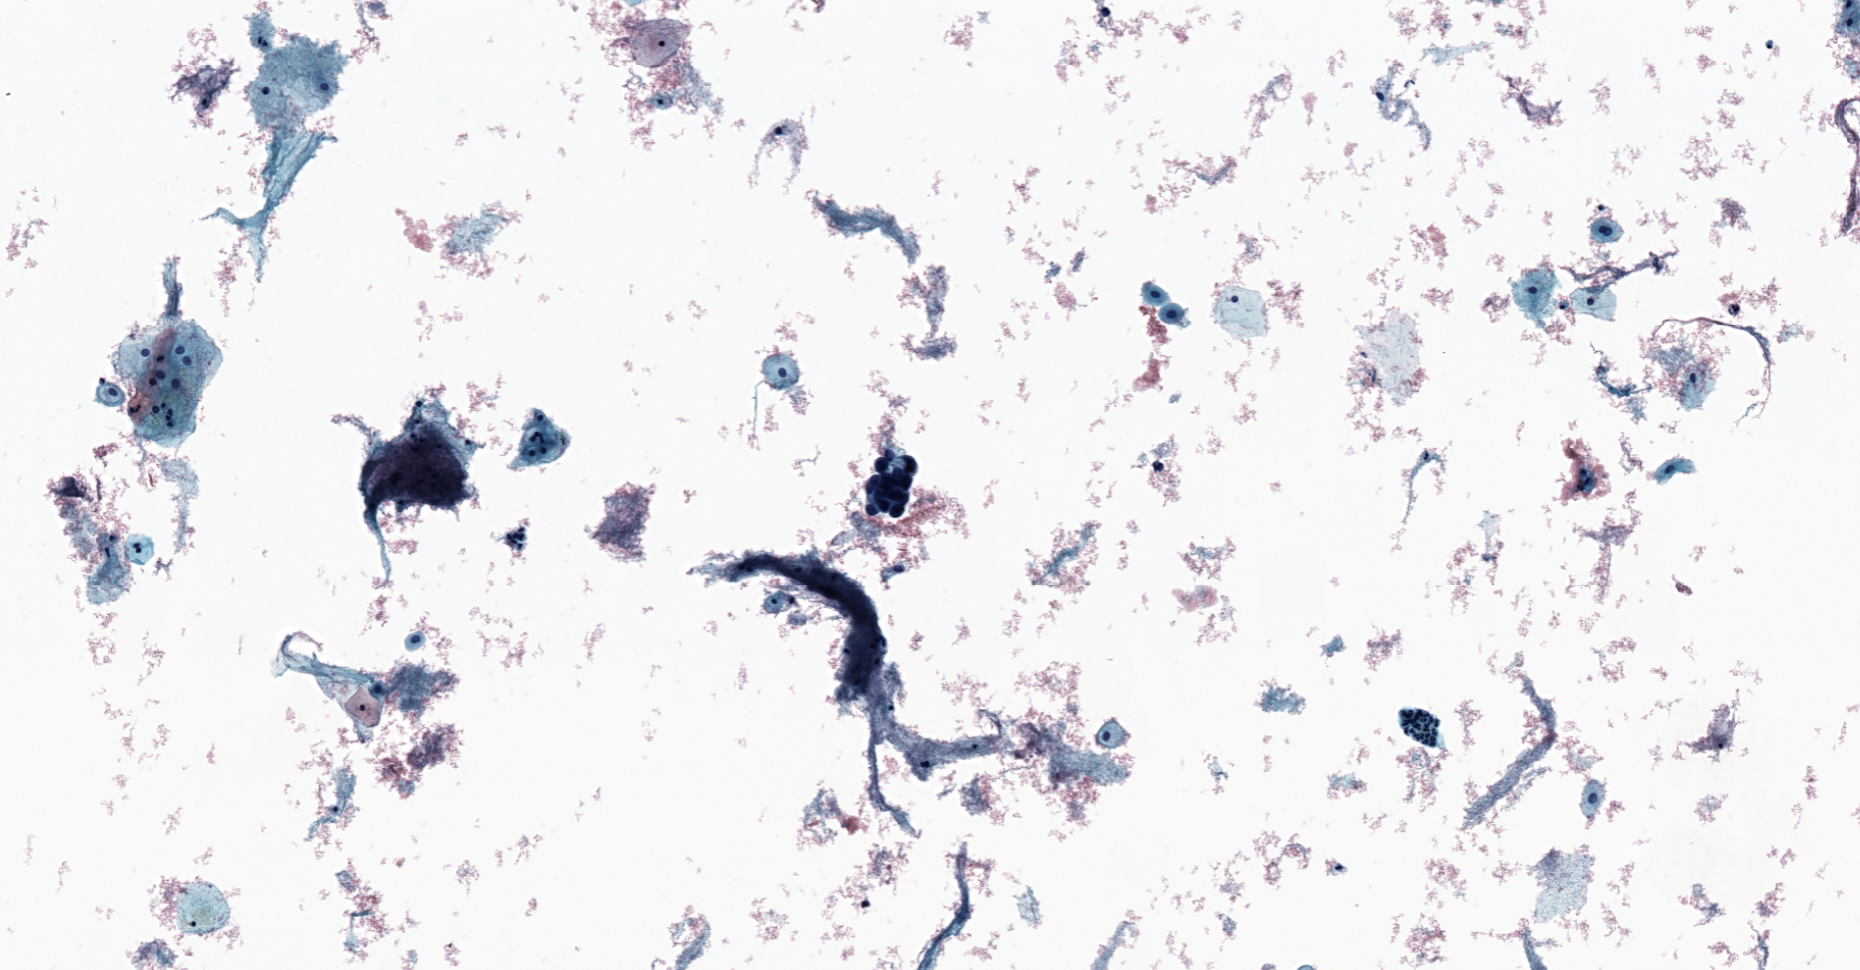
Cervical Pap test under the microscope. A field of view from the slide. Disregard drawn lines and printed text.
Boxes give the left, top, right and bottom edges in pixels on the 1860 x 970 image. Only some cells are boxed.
- left=364, top=677, right=400, bottom=718: squamous metaplasia
- left=387, top=620, right=437, bottom=659: squamous metaplasia
- left=1132, top=269, right=1198, bottom=339: squamous metaplasia
- left=1386, top=690, right=1461, bottom=762: neutrophil(s)
- left=1588, top=204, right=1636, bottom=252: squamous metaplasia